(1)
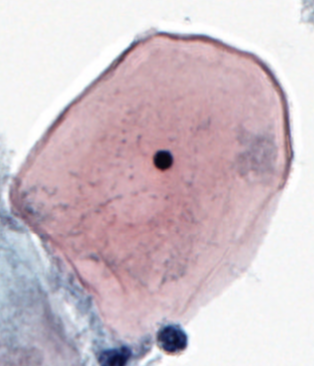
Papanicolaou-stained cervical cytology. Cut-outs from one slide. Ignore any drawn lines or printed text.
Superficial squamous cell(s).
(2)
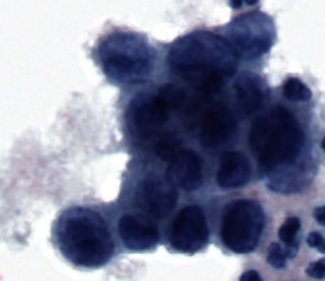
The finding here is HSIL.
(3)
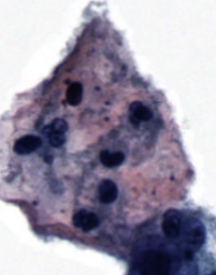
The finding here is superficial squamous cell(s).
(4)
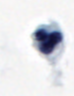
This shows neutrophil(s).
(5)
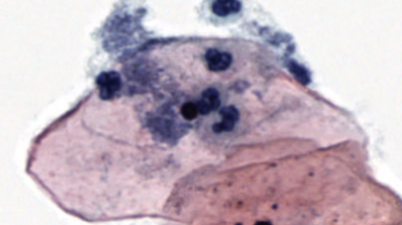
The finding here is superficial squamous cell(s).